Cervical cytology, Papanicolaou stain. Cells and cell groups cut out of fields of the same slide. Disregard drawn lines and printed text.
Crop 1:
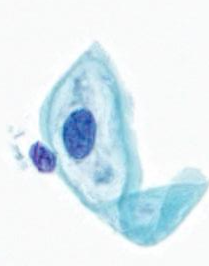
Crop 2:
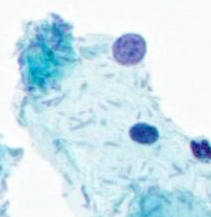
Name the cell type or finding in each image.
Crop 1: low-grade squamous intraepithelial lesion (LSIL)
Crop 2: superficial squamous cell(s)